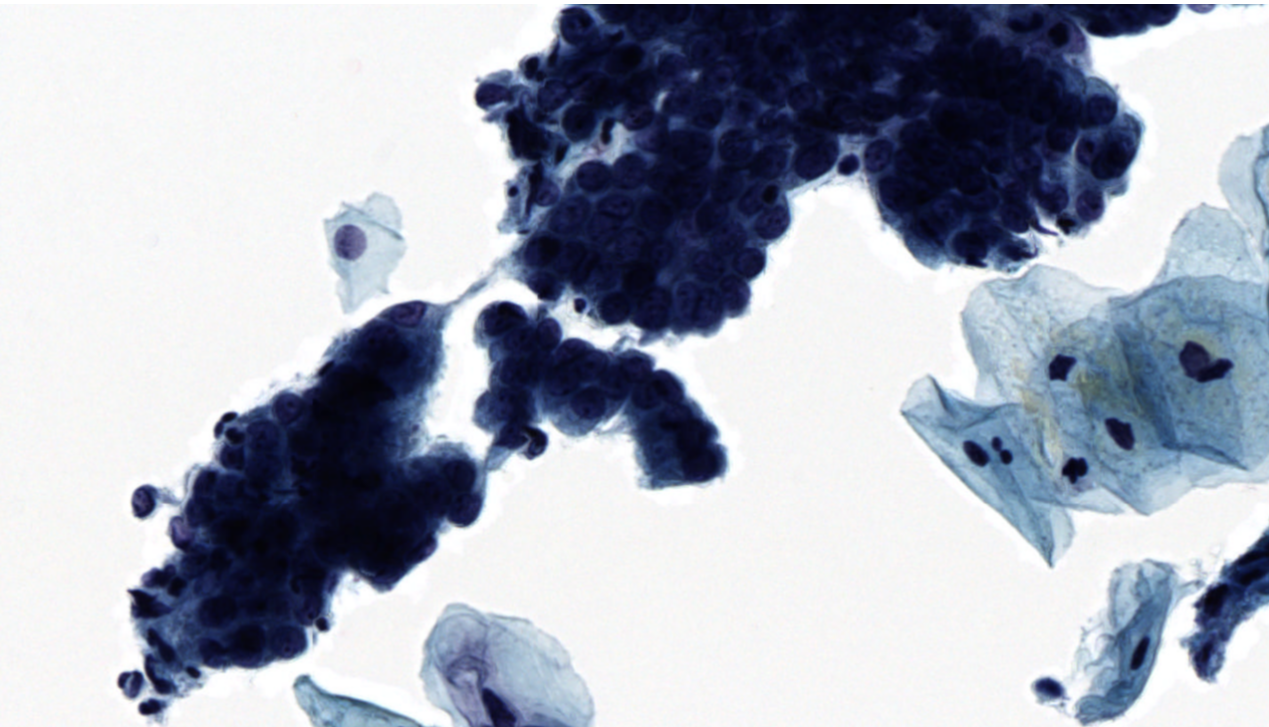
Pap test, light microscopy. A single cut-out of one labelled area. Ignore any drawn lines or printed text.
Finding: endocervical cell(s)
Category: normal cellular component